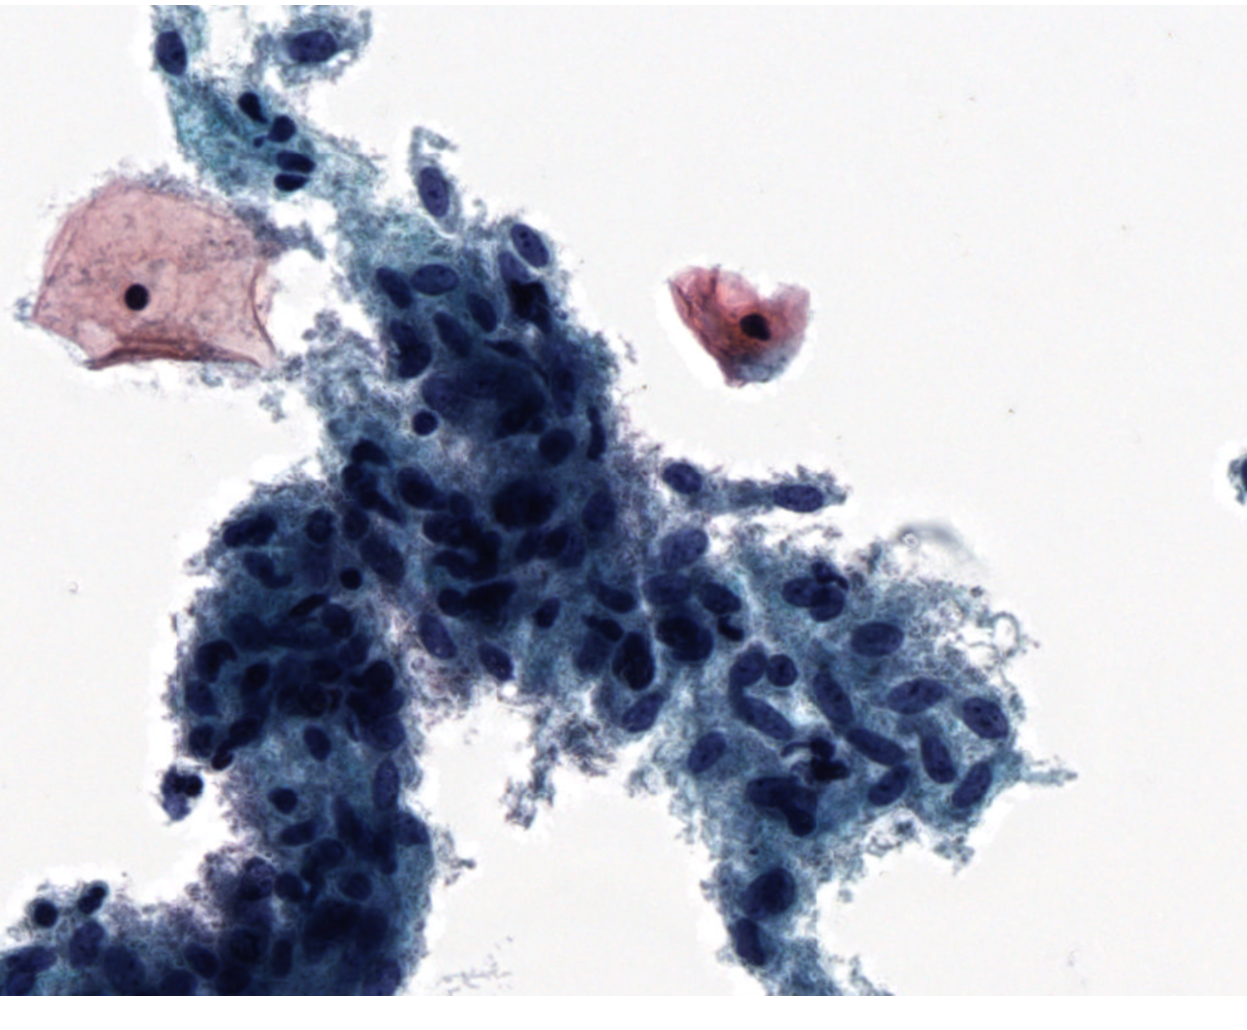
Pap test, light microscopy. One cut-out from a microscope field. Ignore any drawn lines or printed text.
Read as endocervical cell(s).